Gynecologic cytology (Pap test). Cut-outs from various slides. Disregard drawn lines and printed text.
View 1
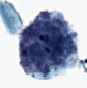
Finding: Gardnerella vaginalis
Category: organism
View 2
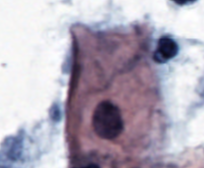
Finding: superficial squamous cell(s)
Category: normal cellular component